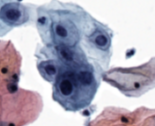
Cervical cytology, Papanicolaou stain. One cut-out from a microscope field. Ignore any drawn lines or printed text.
This shows LSIL.